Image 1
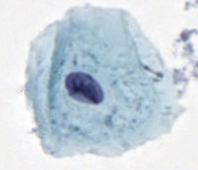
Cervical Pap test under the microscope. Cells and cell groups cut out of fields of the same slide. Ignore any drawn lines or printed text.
The finding here is intermediate squamous cell(s).
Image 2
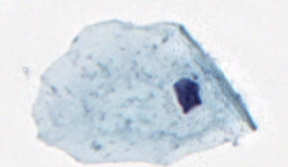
Interpretation: intermediate squamous cell(s).
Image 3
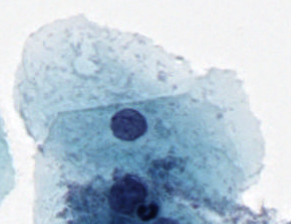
This shows intermediate squamous cell(s).
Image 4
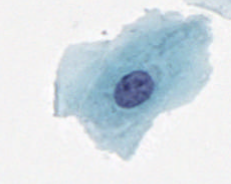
Intermediate squamous cell(s).
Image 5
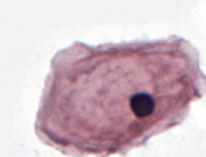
Superficial squamous cell(s).
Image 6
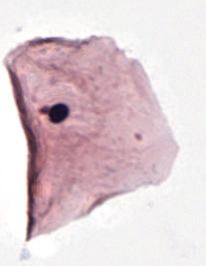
This shows superficial squamous cell(s).